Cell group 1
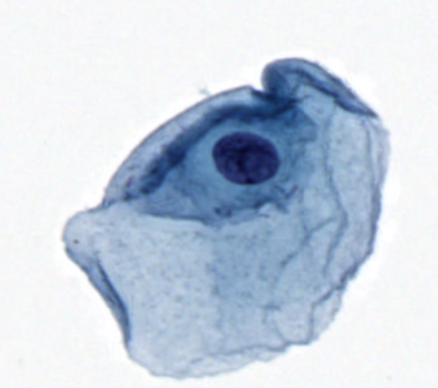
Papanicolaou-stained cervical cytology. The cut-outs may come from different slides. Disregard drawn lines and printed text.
Atypical squamous cells of undetermined significance (ASC-US). Category: epithelial cell abnormality, squamous.
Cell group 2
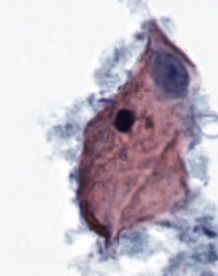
This shows superficial squamous cell(s).
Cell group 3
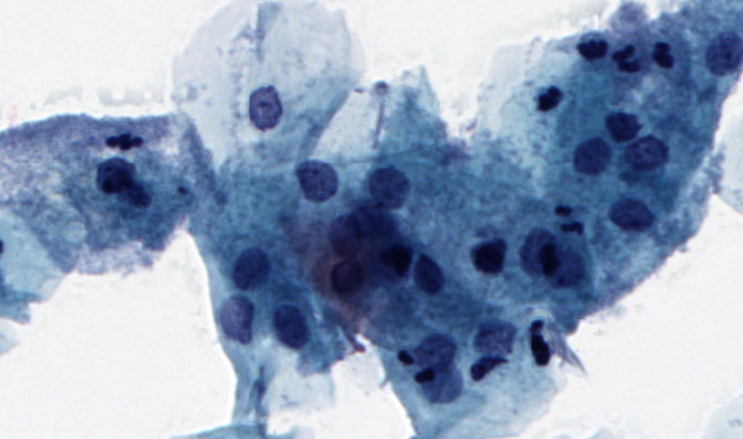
Interpretation: Candida spp.
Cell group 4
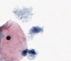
Seen here: Trichomonas vaginalis (category: organism).